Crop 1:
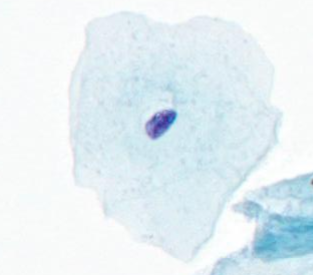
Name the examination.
Gynecologic cytology (Pap test).
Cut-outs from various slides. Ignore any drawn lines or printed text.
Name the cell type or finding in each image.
Read as intermediate squamous cell(s).
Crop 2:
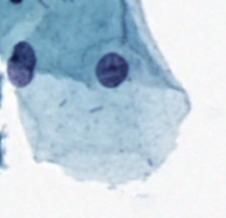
This shows intermediate squamous cell(s).
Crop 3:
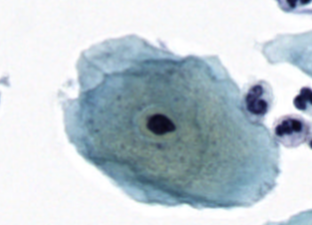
This shows superficial squamous cell(s).
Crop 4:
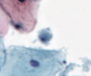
Trichomonas vaginalis.
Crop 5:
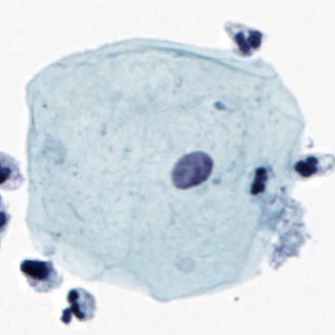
Read as intermediate squamous cell(s).
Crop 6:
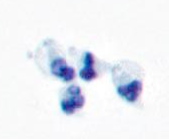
Interpretation: polymorphonuclear neutrophil(s).
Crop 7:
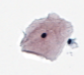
The finding here is superficial squamous cell(s).
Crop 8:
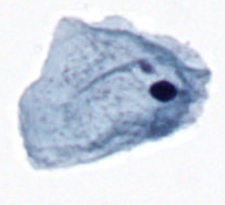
Read as superficial squamous cell(s).